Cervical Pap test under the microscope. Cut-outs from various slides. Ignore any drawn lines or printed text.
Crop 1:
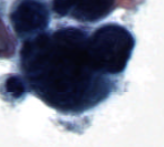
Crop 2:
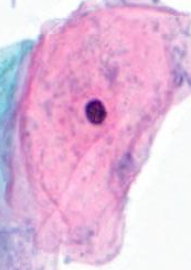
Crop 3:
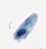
Crop 1: HSIL
Crop 2: superficial squamous cell(s)
Crop 3: squamous metaplasia